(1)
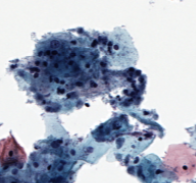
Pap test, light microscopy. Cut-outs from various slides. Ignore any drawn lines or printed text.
{"finding": "Gardnerella vaginalis", "category": "organism"}
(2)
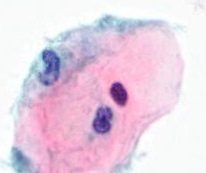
{"finding": "superficial squamous cell(s)", "category": "normal cellular component"}
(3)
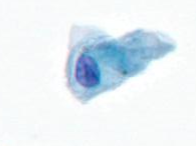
{"finding": "LSIL", "category": "epithelial cell abnormality, squamous"}
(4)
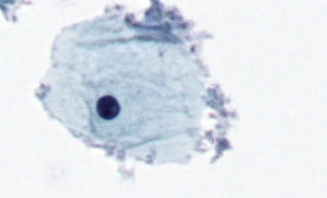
{"finding": "superficial squamous cell(s)", "category": "normal cellular component"}
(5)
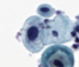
{"finding": "HSIL", "category": "epithelial cell abnormality, squamous"}